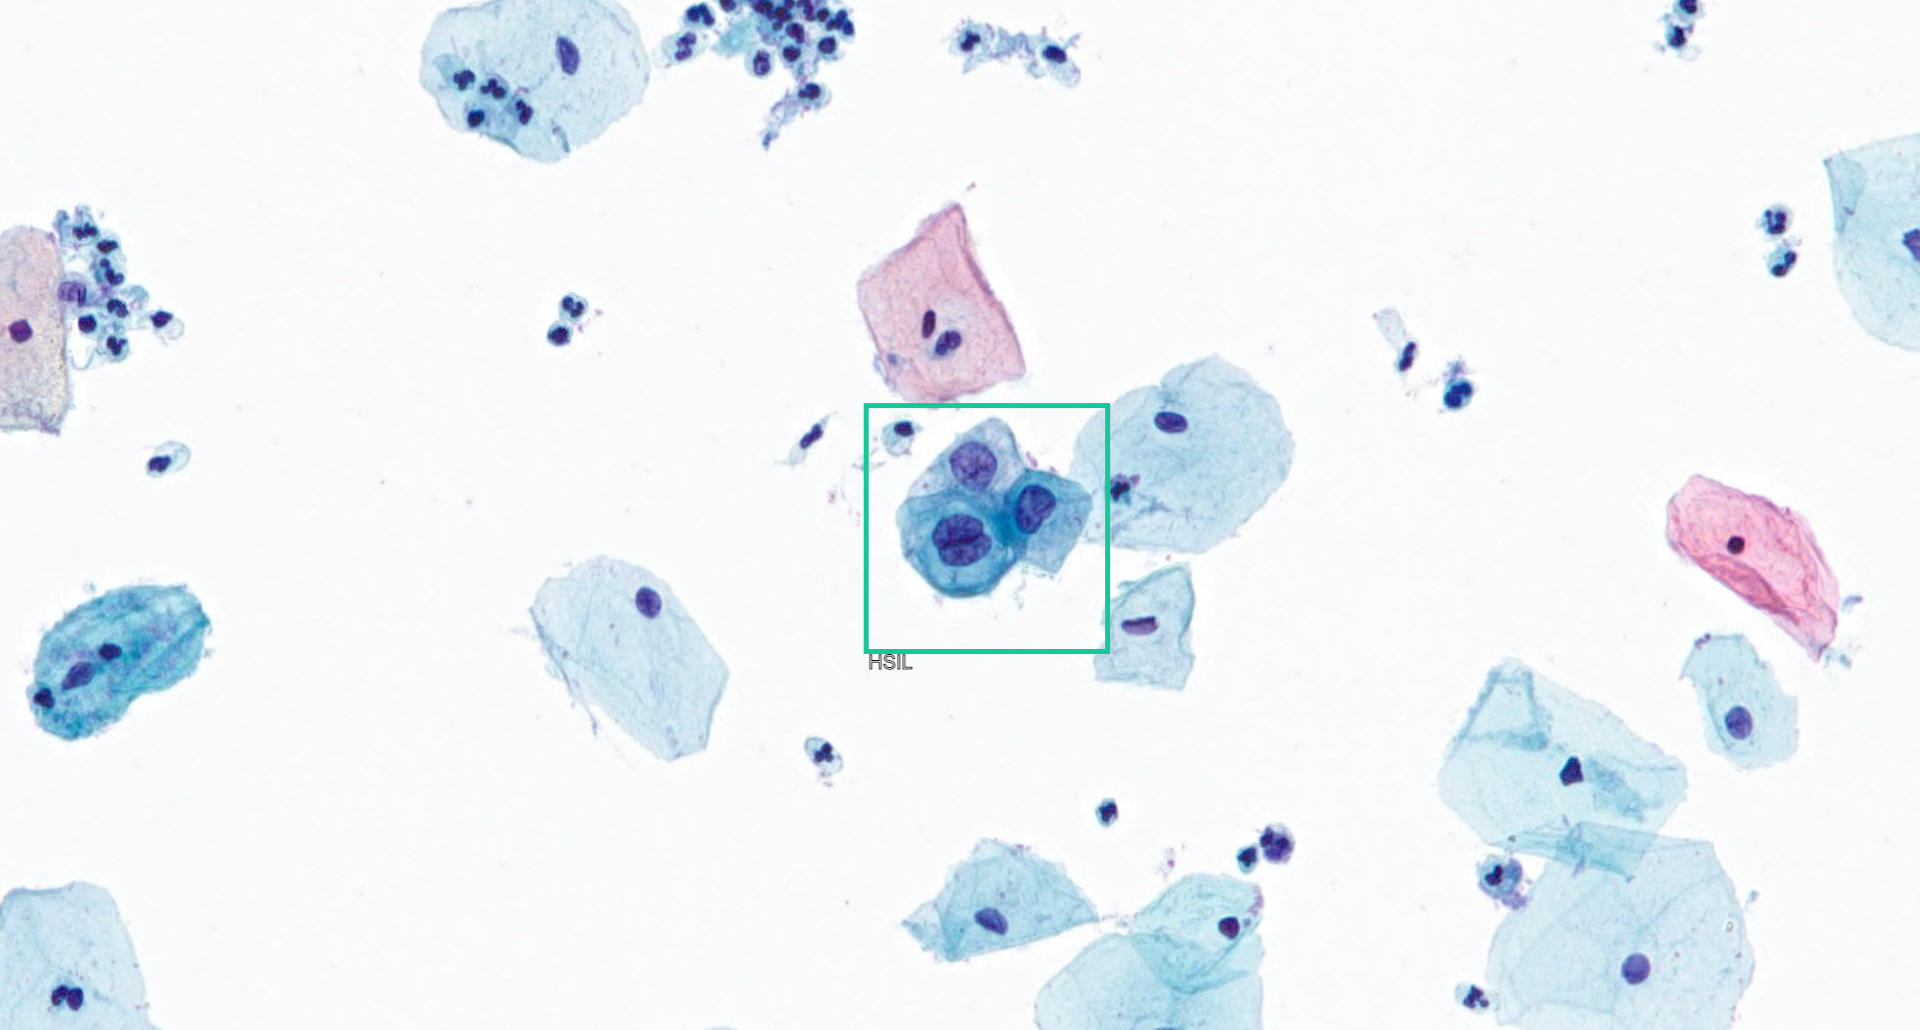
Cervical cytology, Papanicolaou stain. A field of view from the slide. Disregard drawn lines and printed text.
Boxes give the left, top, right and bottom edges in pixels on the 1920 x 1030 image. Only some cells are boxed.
1. Neutrophil(s): left=22, top=153, right=221, bottom=406
2. Intermediate squamous cell(s): left=474, top=539, right=789, bottom=798
3. LSIL: left=866, top=406, right=1108, bottom=651
4. Intermediate squamous cell(s): left=886, top=796, right=1112, bottom=999
5. Superficial squamous cell(s): left=1633, top=403, right=1868, bottom=663